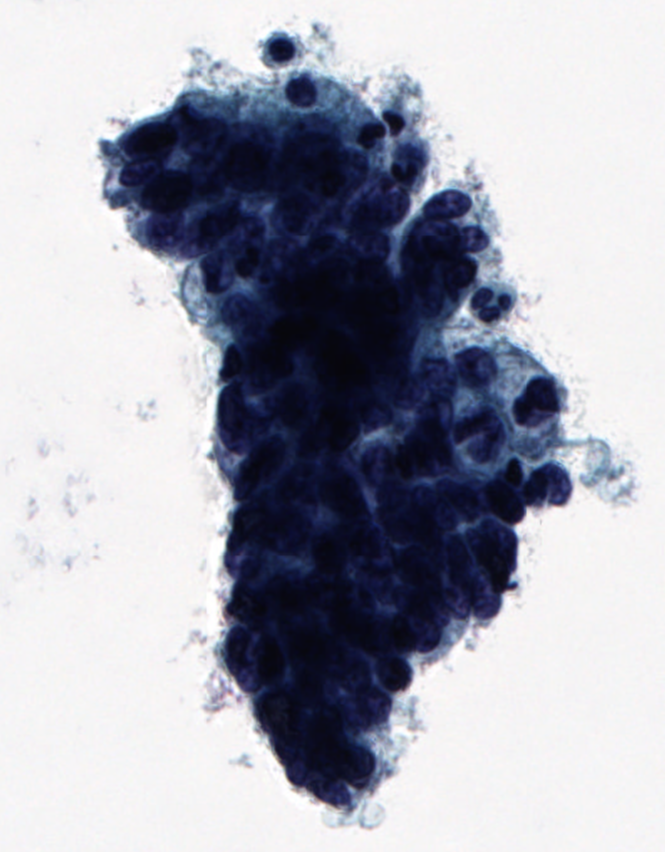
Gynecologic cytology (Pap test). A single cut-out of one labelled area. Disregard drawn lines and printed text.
Finding: adenocarcinoma in situ
Category: epithelial cell abnormality, glandular